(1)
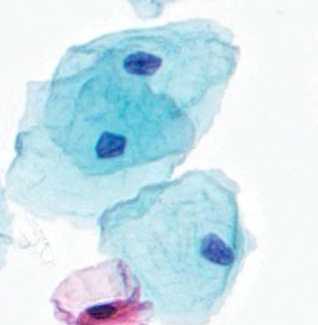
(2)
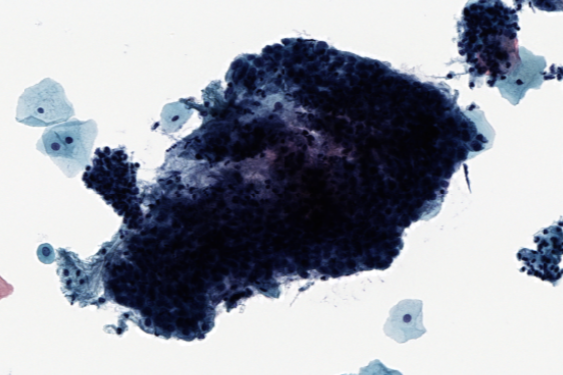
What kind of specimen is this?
Papanicolaou-stained cervical cytology.
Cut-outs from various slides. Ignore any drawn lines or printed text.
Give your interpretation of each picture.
Image 1: intermediate squamous cell(s)
Image 2: endometrial cells